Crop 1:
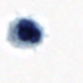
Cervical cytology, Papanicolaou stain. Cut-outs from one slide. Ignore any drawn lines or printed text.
Finding: neutrophil(s)
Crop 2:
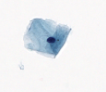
Finding: intermediate squamous cell(s)
Category: normal cellular component
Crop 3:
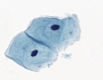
Finding: intermediate squamous cell(s)
Category: normal cellular component
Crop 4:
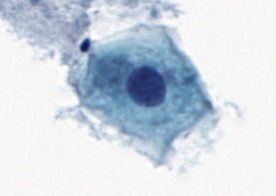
Finding: intermediate squamous cell(s)
Category: normal cellular component